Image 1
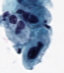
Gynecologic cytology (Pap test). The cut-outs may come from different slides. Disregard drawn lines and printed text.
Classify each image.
Atypical squamous cells, cannot exclude HSIL (ASC-H). Category: epithelial cell abnormality, squamous.
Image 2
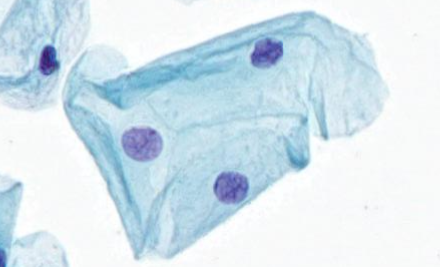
Interpretation: intermediate squamous cell(s).
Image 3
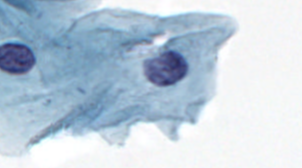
Intermediate squamous cell(s).